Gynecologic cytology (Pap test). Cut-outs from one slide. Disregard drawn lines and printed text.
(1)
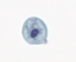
Seen here: parabasal cell(s) (category: normal cellular component).
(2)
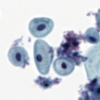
The finding here is parabasal cell(s).
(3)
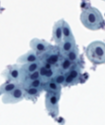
Atypical squamous cells, cannot exclude HSIL (ASC-H). Category: epithelial cell abnormality, squamous.
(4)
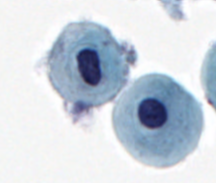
Read as parabasal cell(s).
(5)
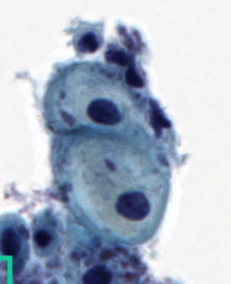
Interpretation: parabasal cell(s).